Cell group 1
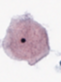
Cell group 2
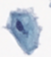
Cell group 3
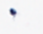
Papanicolaou-stained cervical cytology.
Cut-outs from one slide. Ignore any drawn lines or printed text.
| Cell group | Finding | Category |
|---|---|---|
| 1 | superficial squamous cell(s) | normal cellular component |
| 2 | intermediate squamous cell(s) | normal cellular component |
| 3 | neutrophil(s) | - |